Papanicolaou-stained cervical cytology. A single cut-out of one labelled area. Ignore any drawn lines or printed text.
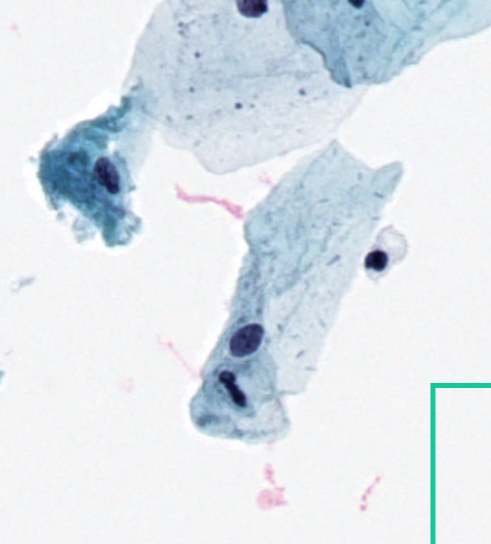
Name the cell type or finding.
Interpretation: intermediate squamous cell(s).